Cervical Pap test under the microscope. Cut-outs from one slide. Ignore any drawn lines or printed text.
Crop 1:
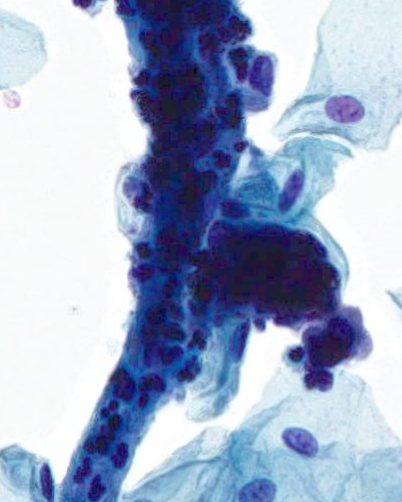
Seen here: high-grade squamous intraepithelial lesion (HSIL) (category: epithelial cell abnormality, squamous).
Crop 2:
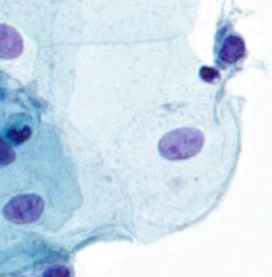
Read as intermediate squamous cell(s).
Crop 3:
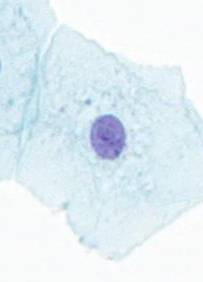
The finding here is intermediate squamous cell(s).
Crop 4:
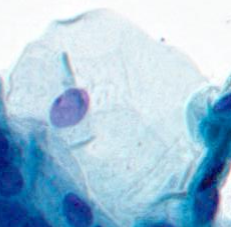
Intermediate squamous cell(s).
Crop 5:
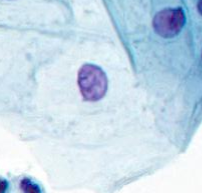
The finding here is intermediate squamous cell(s).